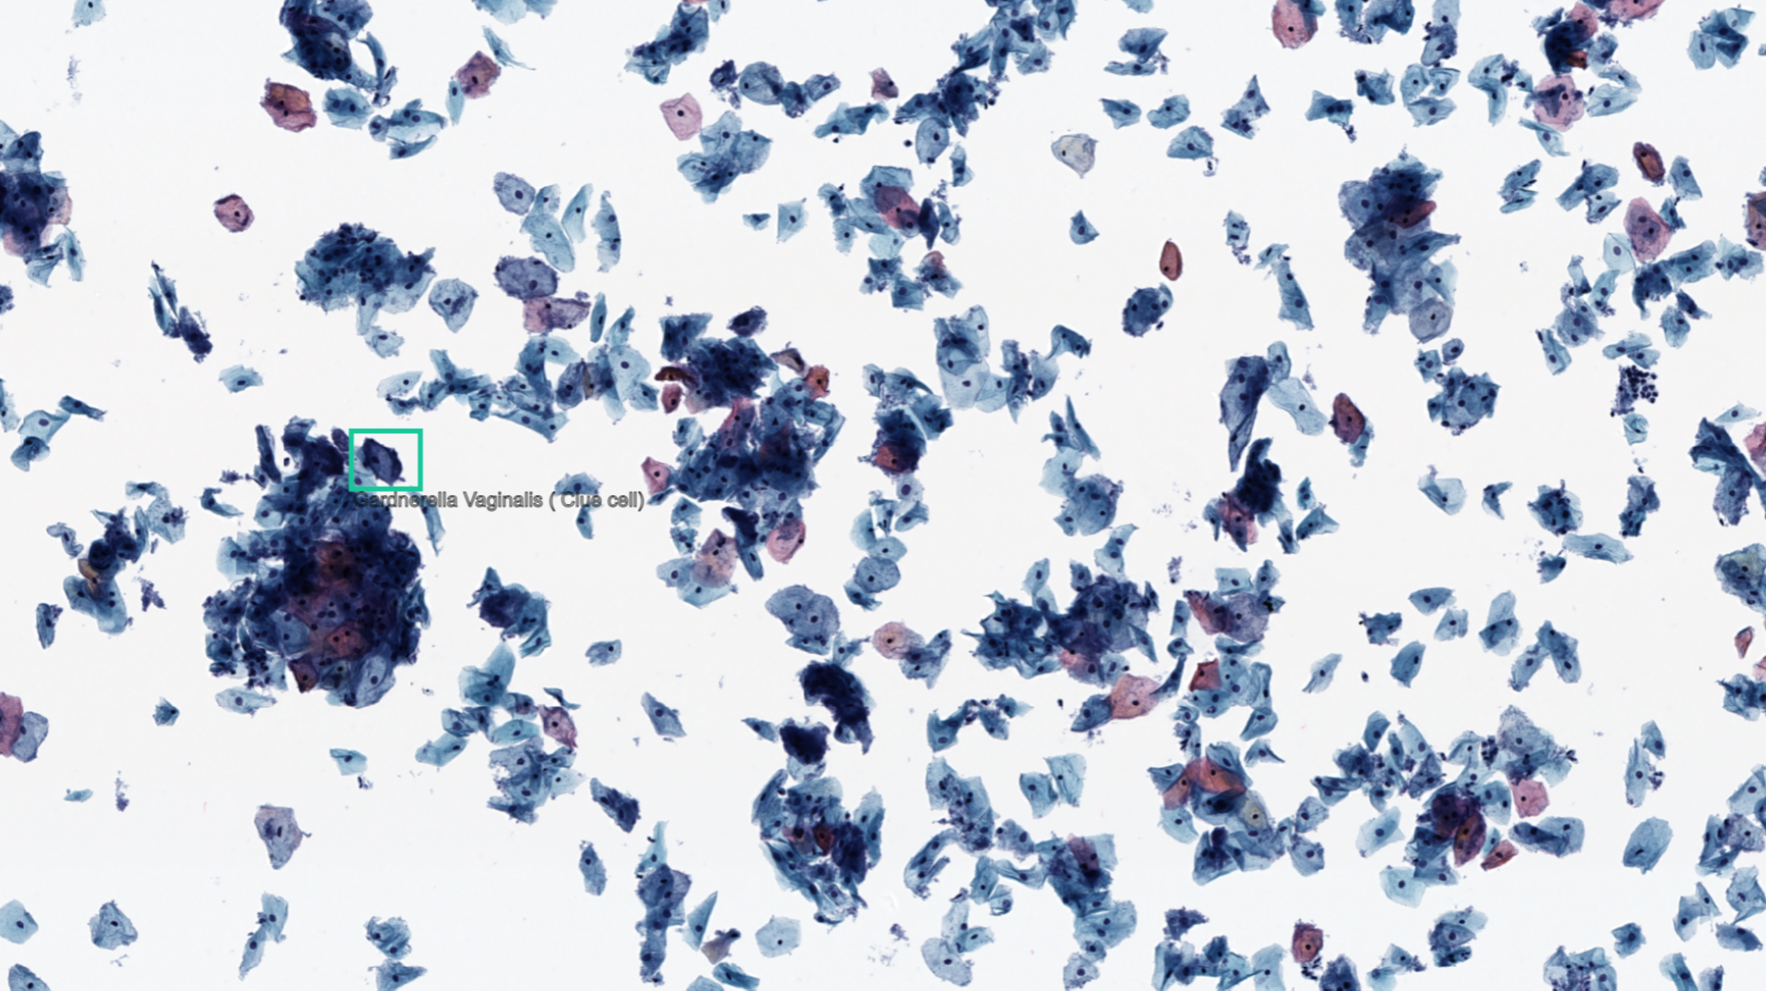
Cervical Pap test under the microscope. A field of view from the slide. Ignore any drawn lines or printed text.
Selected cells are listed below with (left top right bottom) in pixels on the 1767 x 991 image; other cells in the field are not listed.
- (76 533 124 577): Gardnerella vaginalis (shift in flora suggestive of bacterial vaginosis)
- (352 432 421 489): Gardnerella vaginalis (shift in flora suggestive of bacterial vaginosis)
- (469 573 553 635): Gardnerella vaginalis (shift in flora suggestive of bacterial vaginosis)
- (999 593 1083 675): Gardnerella vaginalis (shift in flora suggestive of bacterial vaginosis)
- (1121 276 1182 349): Gardnerella vaginalis (shift in flora suggestive of bacterial vaginosis)
- (1336 154 1475 342): Gardnerella vaginalis (shift in flora suggestive of bacterial vaginosis)